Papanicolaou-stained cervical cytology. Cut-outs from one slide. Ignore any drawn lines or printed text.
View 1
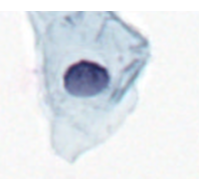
The finding here is intermediate squamous cell(s).
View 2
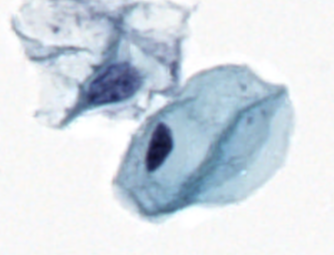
Seen here: superficial squamous cell(s) (category: normal cellular component).
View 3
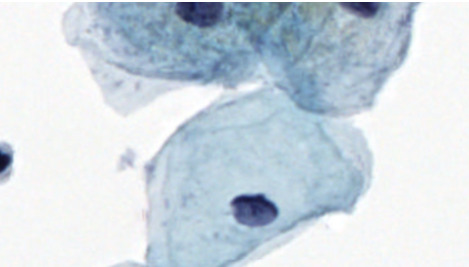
The finding here is intermediate squamous cell(s).
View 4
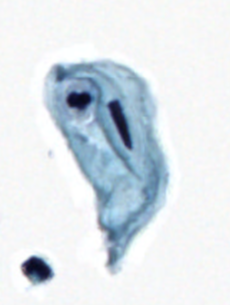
The finding here is superficial squamous cell(s).
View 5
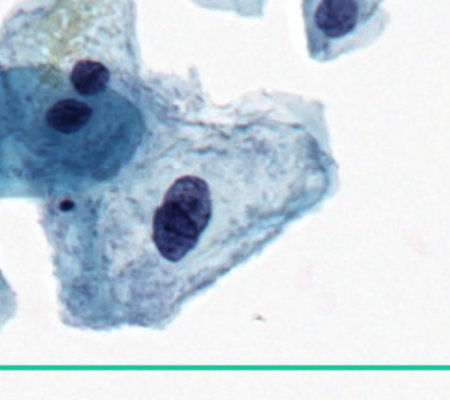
ASC-US. Category: epithelial cell abnormality, squamous.